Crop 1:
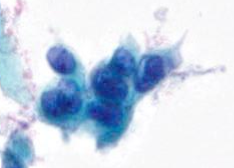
Pap test, light microscopy.
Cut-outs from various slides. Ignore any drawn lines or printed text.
Read as HSIL.
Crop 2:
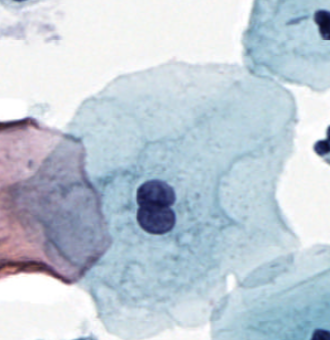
This shows intermediate squamous cell(s).
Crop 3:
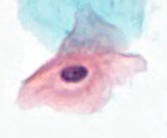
Interpretation: keratotic change.
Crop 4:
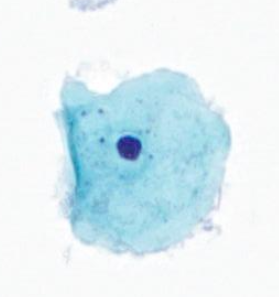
Interpretation: intermediate squamous cell(s).
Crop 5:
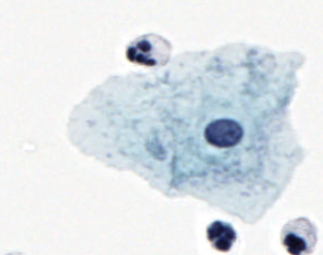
The finding here is intermediate squamous cell(s).